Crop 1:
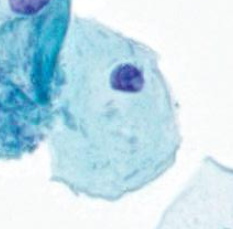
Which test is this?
Cervical Pap test under the microscope.
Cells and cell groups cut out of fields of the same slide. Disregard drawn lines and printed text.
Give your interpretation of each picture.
Interpretation: superficial squamous cell(s).
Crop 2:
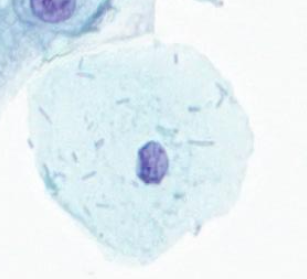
The finding here is superficial squamous cell(s).
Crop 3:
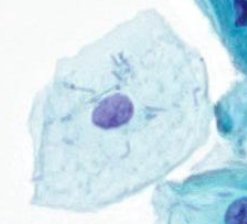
Superficial squamous cell(s). Category: normal cellular component.
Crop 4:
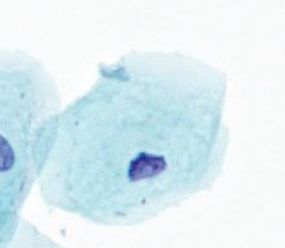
Read as superficial squamous cell(s).